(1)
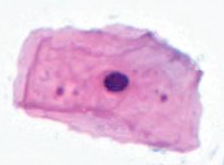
Papanicolaou-stained cervical cytology.
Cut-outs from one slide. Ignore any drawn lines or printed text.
{"finding": "superficial squamous cell(s)", "category": "normal cellular component"}
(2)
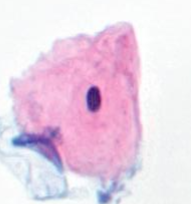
{"finding": "superficial squamous cell(s)", "category": "normal cellular component"}
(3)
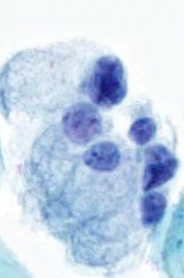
{"finding": "endocervical cell(s)", "category": "normal cellular component"}
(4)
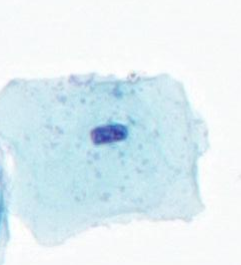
{"finding": "intermediate squamous cell(s)", "category": "normal cellular component"}